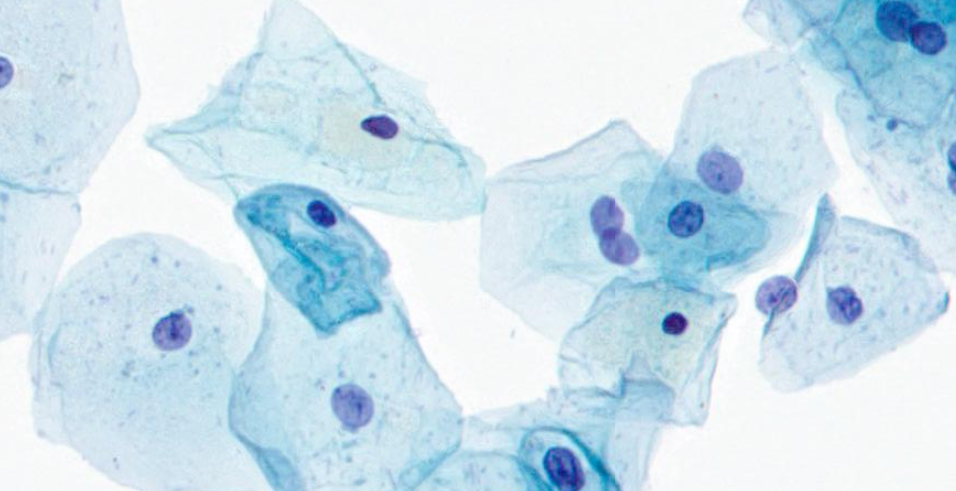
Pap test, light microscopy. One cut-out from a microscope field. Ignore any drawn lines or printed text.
The finding here is intermediate squamous cell(s).